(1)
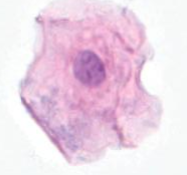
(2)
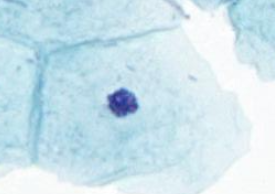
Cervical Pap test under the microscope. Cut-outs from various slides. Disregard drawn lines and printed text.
Image 1: keratotic change
Image 2: superficial squamous cell(s)